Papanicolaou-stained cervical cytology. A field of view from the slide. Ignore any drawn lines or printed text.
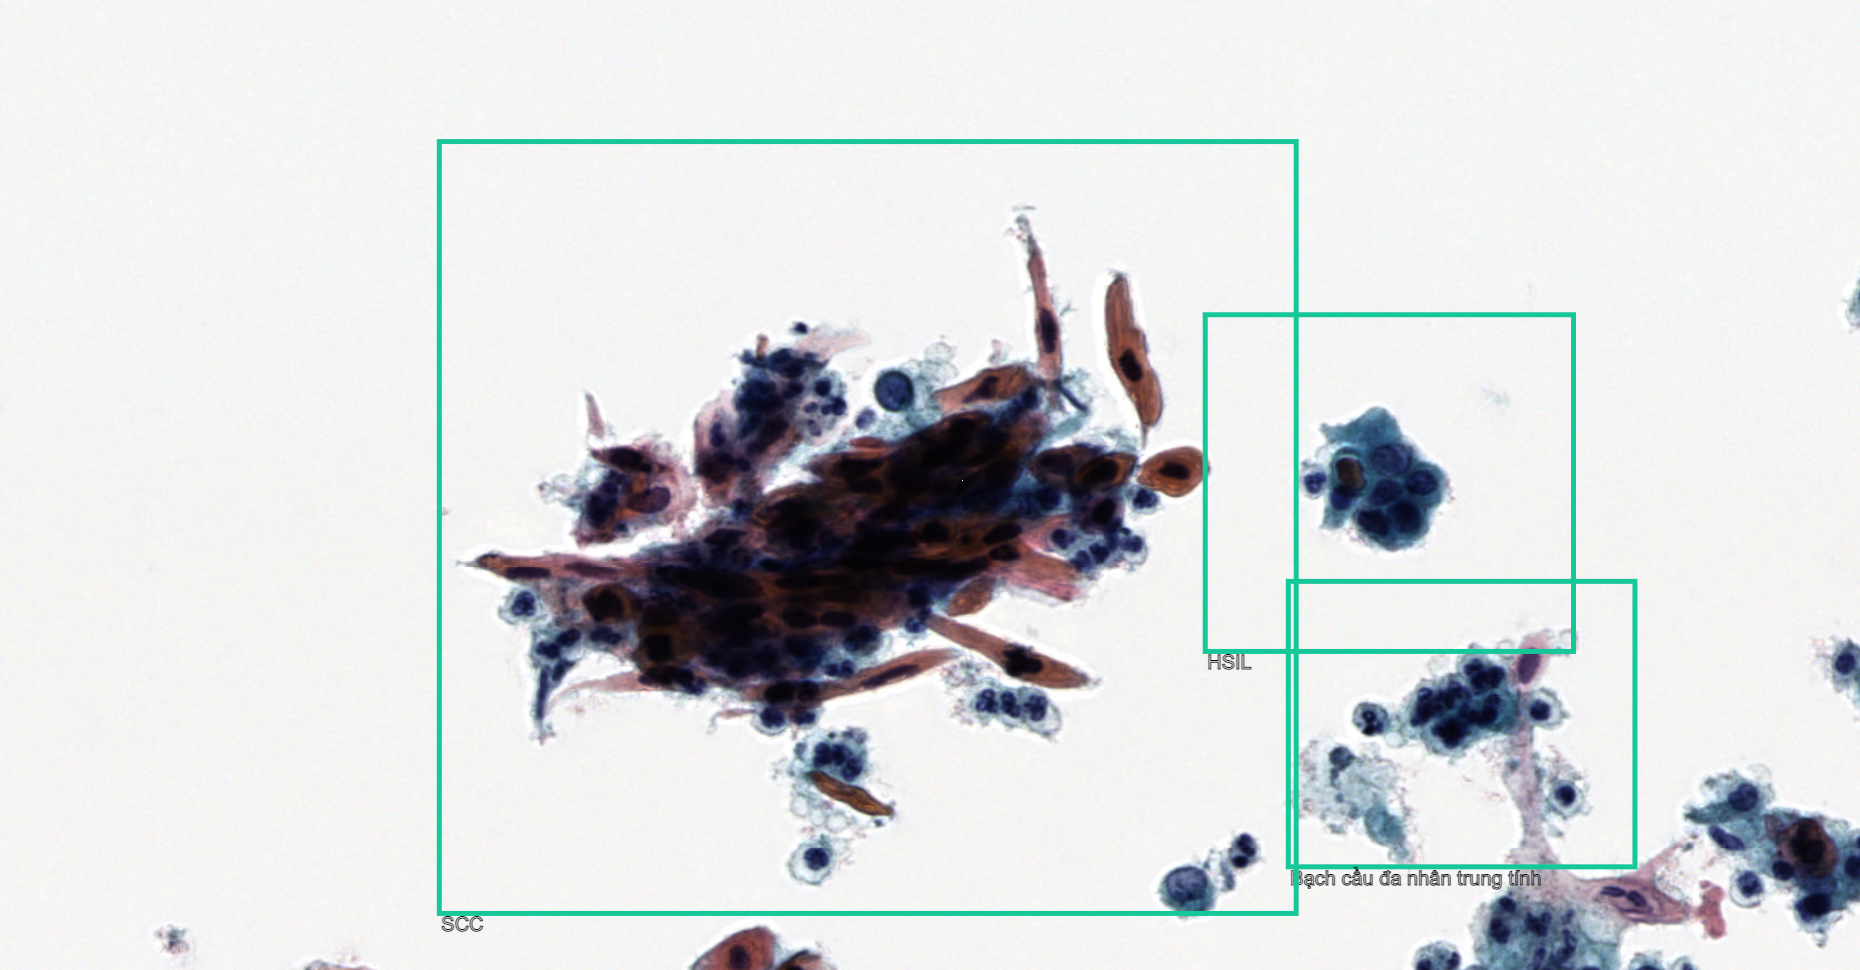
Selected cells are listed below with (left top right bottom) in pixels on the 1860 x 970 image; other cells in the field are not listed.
Squamous cell carcinoma at (439 142 1296 913)
High-grade squamous intraepithelial lesion (HSIL) at (1288 581 1635 867)